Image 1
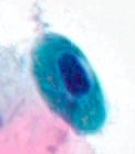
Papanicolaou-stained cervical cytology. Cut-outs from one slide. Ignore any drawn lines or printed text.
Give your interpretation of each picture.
Read as squamous metaplasia.
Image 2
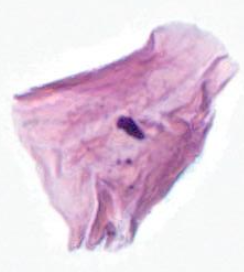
Interpretation: superficial squamous cell(s).
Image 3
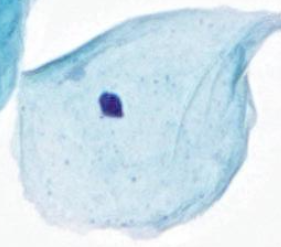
Read as superficial squamous cell(s).
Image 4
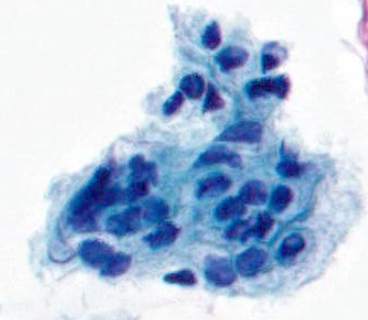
Read as endocervical glandular cell(s).
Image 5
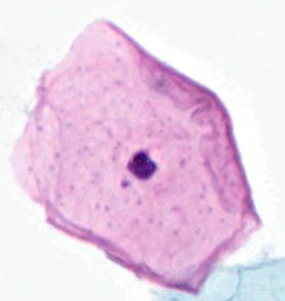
This shows superficial squamous cell(s).
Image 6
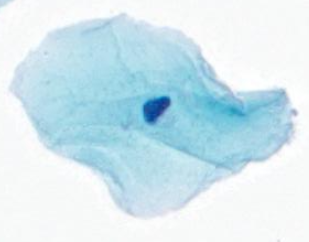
Seen here: superficial squamous cell(s) (category: normal cellular component).
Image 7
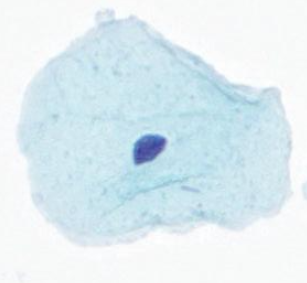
Seen here: superficial squamous cell(s) (category: normal cellular component).
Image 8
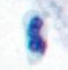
Read as neutrophil(s).